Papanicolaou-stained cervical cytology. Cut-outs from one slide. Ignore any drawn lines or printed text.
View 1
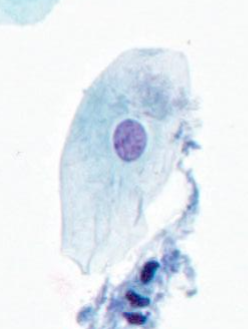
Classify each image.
Intermediate squamous cell(s). Category: normal cellular component.
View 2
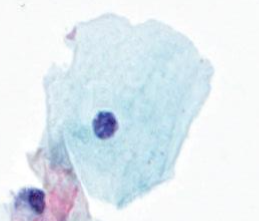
Intermediate squamous cell(s).
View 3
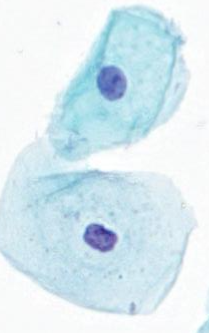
Intermediate squamous cell(s). Category: normal cellular component.
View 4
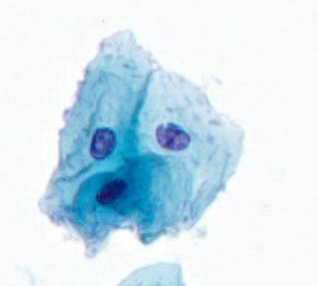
Intermediate squamous cell(s).